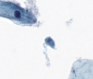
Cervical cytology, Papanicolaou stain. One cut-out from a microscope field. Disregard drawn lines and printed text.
The finding here is Trichomonas vaginalis.